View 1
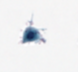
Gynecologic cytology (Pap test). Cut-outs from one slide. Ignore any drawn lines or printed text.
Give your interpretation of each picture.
Seen here: squamous metaplasia (category: non-neoplastic finding).
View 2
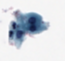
Read as parabasal cell(s).
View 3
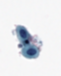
Parabasal cell(s). Category: normal cellular component.